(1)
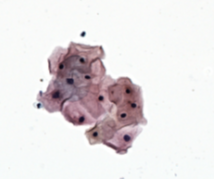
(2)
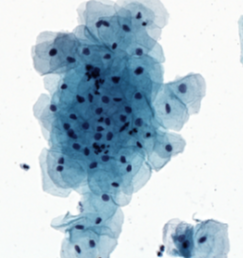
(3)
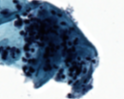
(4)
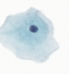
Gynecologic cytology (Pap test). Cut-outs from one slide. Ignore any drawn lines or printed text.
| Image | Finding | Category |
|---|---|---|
| 1 | superficial squamous cell(s) | normal cellular component |
| 2 | intermediate squamous cell(s) | normal cellular component |
| 3 | polymorphonuclear neutrophil(s) | - |
| 4 | intermediate squamous cell(s) | normal cellular component |